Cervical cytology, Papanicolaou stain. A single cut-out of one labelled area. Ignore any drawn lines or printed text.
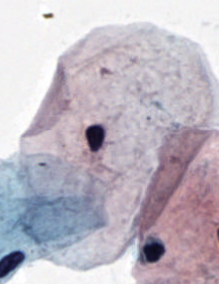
Finding: superficial squamous cell(s)
Category: normal cellular component